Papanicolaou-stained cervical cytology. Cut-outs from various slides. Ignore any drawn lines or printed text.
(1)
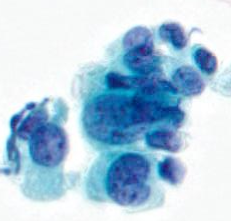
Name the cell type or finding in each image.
The finding here is high-grade squamous intraepithelial lesion (HSIL).
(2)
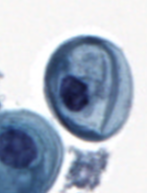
Read as atypical squamous cells of undetermined significance (ASC-US).
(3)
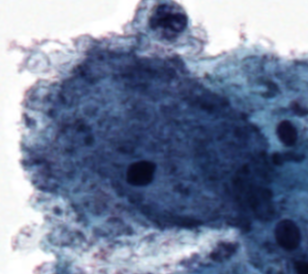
Gardnerella vaginalis. Category: organism.
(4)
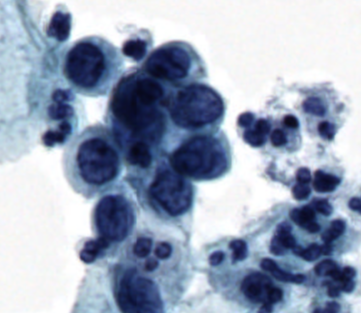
Interpretation: high-grade squamous intraepithelial lesion (HSIL).
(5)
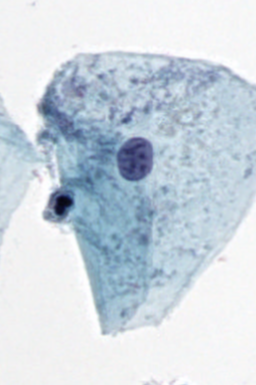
This shows intermediate squamous cell(s).